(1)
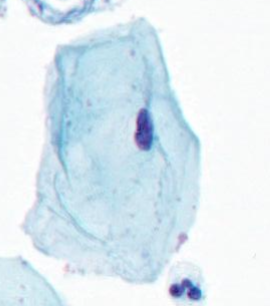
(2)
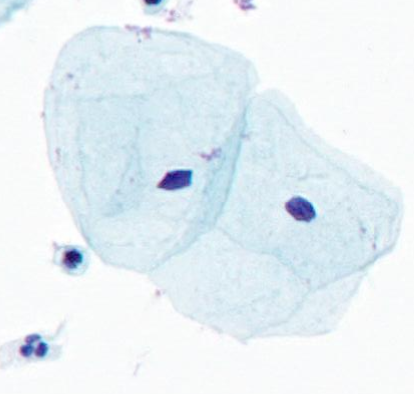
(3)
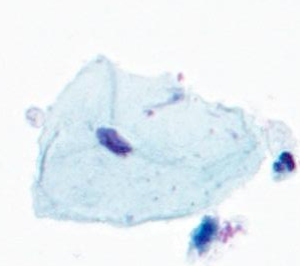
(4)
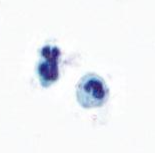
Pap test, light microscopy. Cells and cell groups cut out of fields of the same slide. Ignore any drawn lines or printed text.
{"image_1": "superficial squamous cell(s)", "image_2": "intermediate squamous cell(s)", "image_3": "intermediate squamous cell(s)", "image_4": "neutrophil(s)"}